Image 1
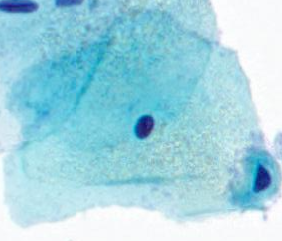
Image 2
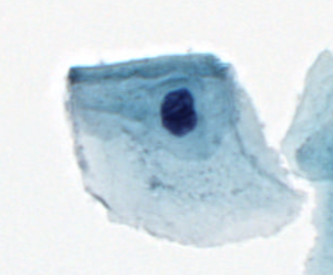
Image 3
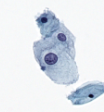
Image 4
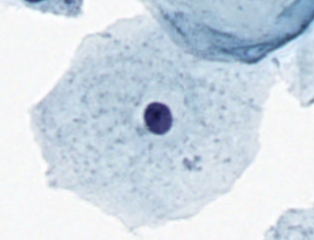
Papanicolaou-stained cervical cytology.
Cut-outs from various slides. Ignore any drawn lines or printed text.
Image 1: superficial squamous cell(s)
Image 2: intermediate squamous cell(s)
Image 3: ASC-US
Image 4: superficial squamous cell(s)